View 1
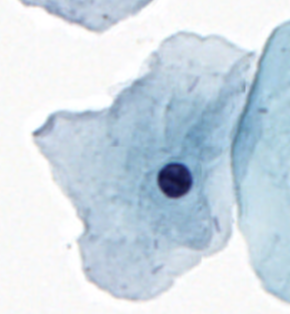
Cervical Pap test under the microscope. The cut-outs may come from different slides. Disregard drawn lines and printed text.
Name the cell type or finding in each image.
Interpretation: superficial squamous cell(s).
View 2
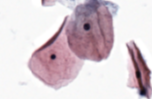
Seen here: superficial squamous cell(s) (category: normal cellular component).
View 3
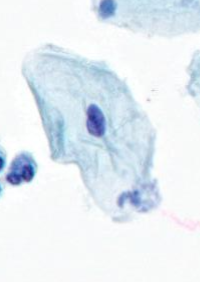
Interpretation: intermediate squamous cell(s).
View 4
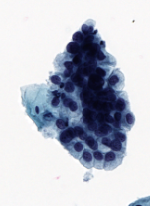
Read as high-grade squamous intraepithelial lesion (HSIL).
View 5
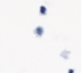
Read as Trichomonas vaginalis.